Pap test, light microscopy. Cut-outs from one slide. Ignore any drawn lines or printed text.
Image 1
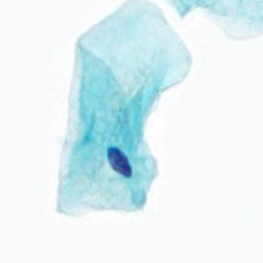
Finding: intermediate squamous cell(s)
Category: normal cellular component
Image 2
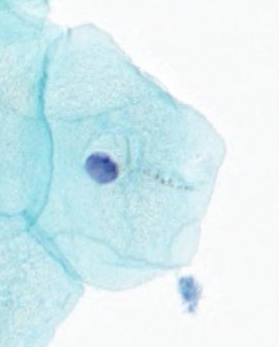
Finding: intermediate squamous cell(s)
Category: normal cellular component
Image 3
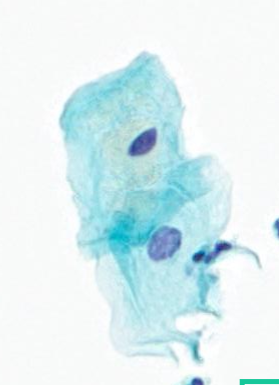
Finding: intermediate squamous cell(s)
Category: normal cellular component
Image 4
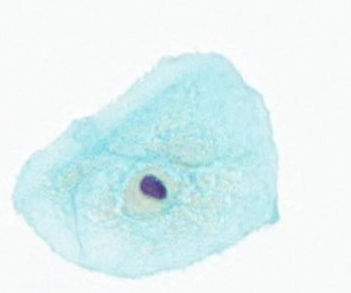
Finding: intermediate squamous cell(s)
Category: normal cellular component
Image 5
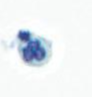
Finding: neutrophil(s)
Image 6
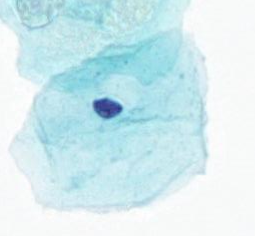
Finding: intermediate squamous cell(s)
Category: normal cellular component
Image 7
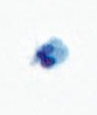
Finding: neutrophil(s)
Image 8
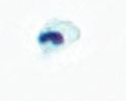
Finding: neutrophil(s)